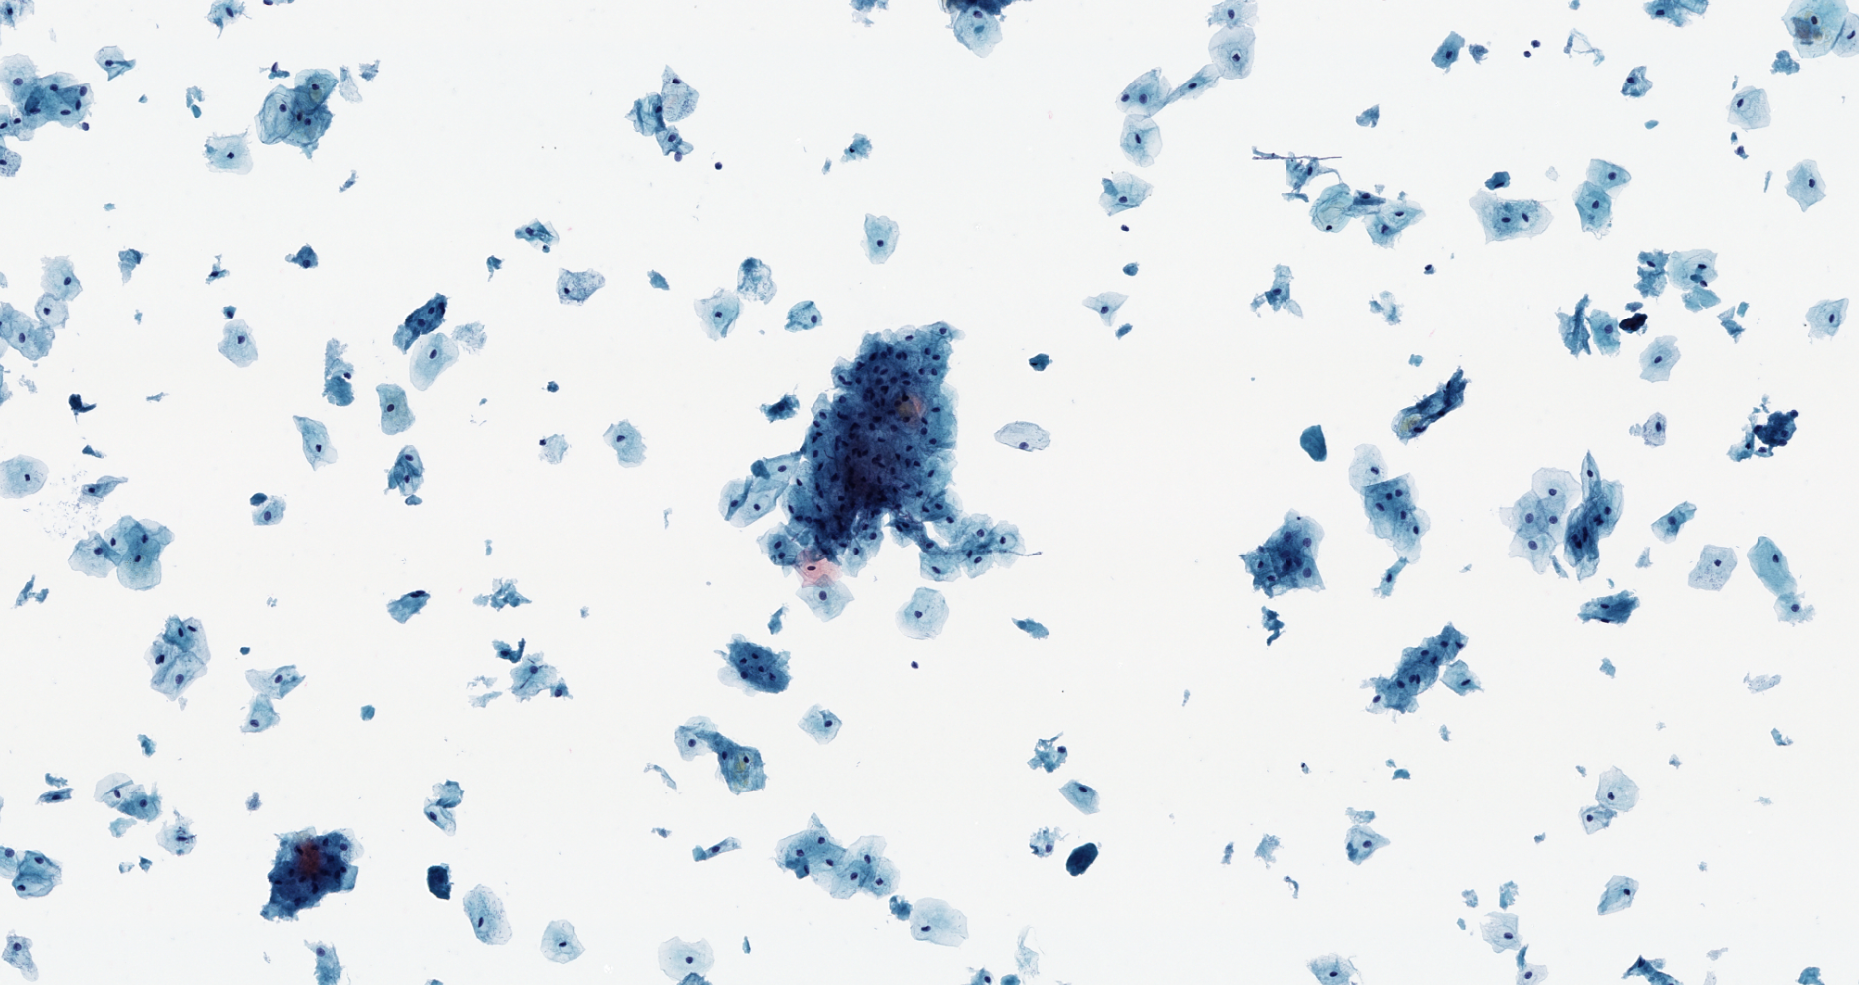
Gynecologic cytology (Pap test).
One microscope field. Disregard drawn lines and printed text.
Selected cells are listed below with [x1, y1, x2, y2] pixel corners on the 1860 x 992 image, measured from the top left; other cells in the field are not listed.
- [781, 532, 853, 601]: superficial squamous cell(s)
- [850, 201, 926, 281]: superficial squamous cell(s)
- [888, 481, 1078, 609]: fungal organisms morphologically consistent with Candida spp.
- [1230, 125, 1366, 173]: fungal organisms morphologically consistent with Candida spp.